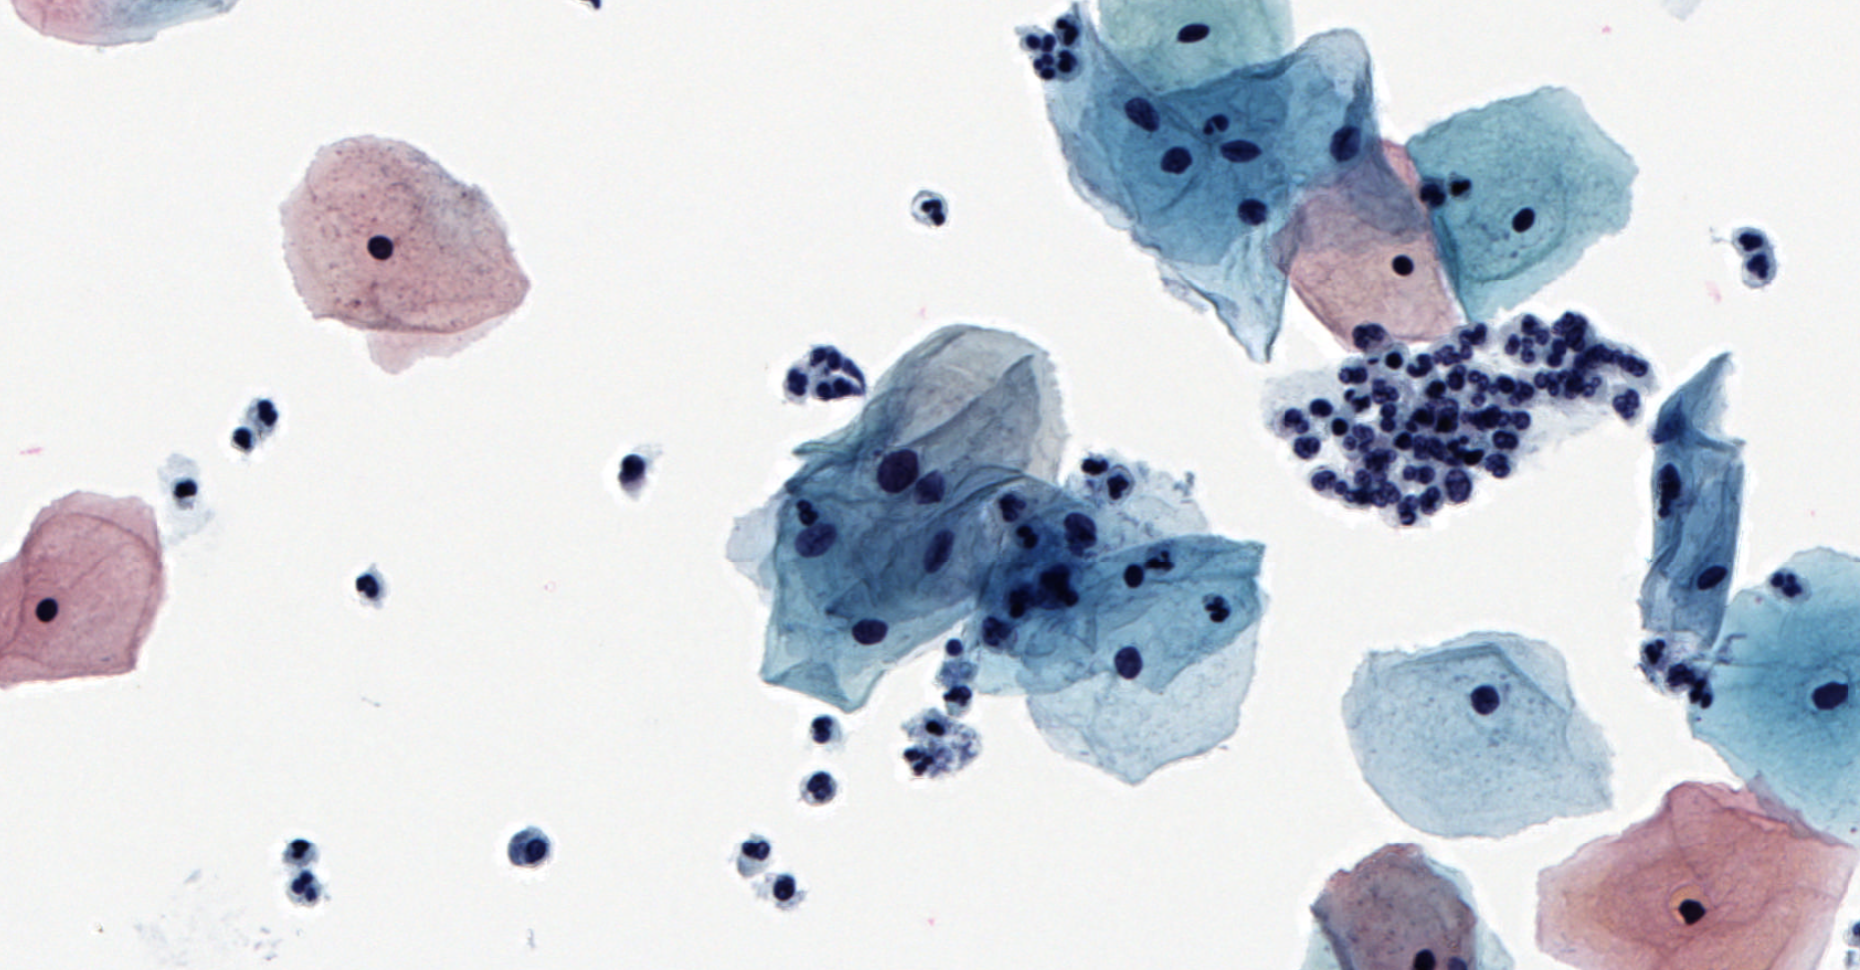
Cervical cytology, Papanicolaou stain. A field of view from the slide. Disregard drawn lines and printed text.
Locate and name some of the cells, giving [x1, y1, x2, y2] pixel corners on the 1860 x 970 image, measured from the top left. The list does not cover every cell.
Superficial squamous cell(s) at [0, 469, 199, 713]
Superficial squamous cell(s) at [229, 119, 588, 394]
Intermediate squamous cell(s) at [706, 285, 1088, 657]
Superficial squamous cell(s) at [1252, 56, 1716, 366]
Intermediate squamous cell(s) at [1630, 543, 1860, 823]